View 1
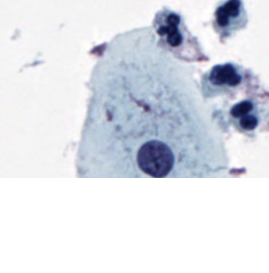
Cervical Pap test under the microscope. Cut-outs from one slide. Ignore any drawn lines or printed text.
Finding: intermediate squamous cell(s)
Category: normal cellular component
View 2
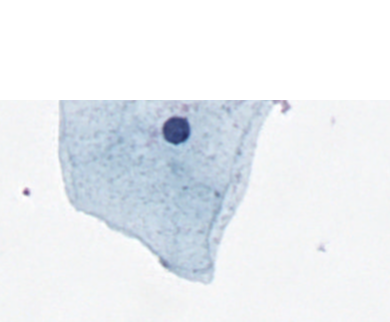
Finding: intermediate squamous cell(s)
Category: normal cellular component
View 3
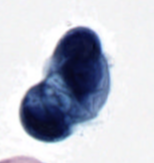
Finding: ASC-H
Category: epithelial cell abnormality, squamous
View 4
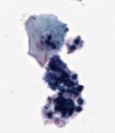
Finding: Gardnerella vaginalis
Category: organism
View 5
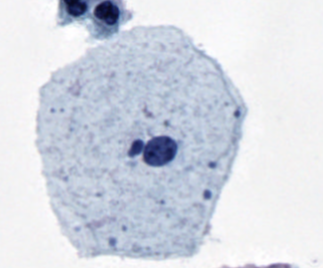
Finding: intermediate squamous cell(s)
Category: normal cellular component
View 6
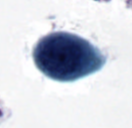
Finding: ASC-H
Category: epithelial cell abnormality, squamous
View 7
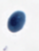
Finding: squamous metaplasia
Category: non-neoplastic finding
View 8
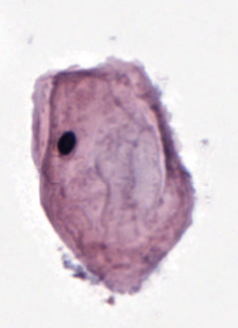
Finding: superficial squamous cell(s)
Category: normal cellular component